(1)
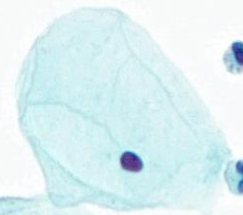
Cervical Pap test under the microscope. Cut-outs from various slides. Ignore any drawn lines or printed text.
Superficial squamous cell(s). Category: normal cellular component.
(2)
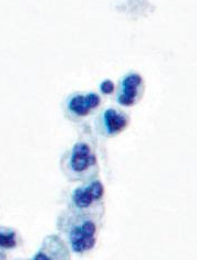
Neutrophil(s).